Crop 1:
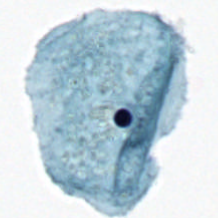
Papanicolaou-stained cervical cytology.
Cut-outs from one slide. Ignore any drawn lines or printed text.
Seen here: superficial squamous cell(s) (category: normal cellular component).
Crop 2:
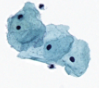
The finding here is superficial squamous cell(s).
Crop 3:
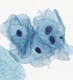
Interpretation: intermediate squamous cell(s).
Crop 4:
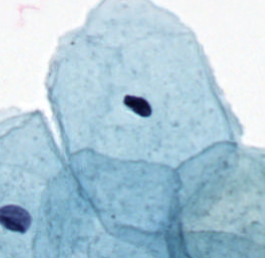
The finding here is superficial squamous cell(s).
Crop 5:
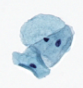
Superficial squamous cell(s). Category: normal cellular component.
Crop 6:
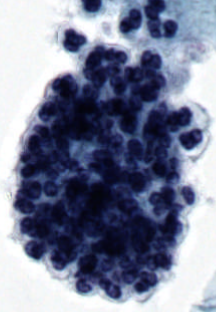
Read as neutrophil(s).
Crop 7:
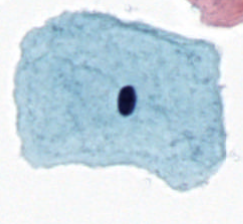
Read as superficial squamous cell(s).
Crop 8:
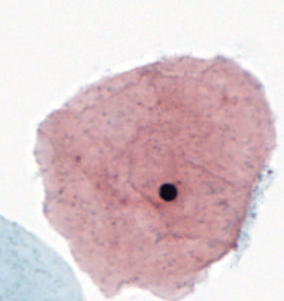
Read as superficial squamous cell(s).